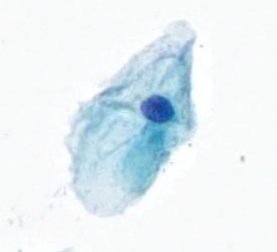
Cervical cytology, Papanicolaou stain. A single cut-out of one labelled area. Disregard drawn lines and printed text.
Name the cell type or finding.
Seen here: intermediate squamous cell(s) (category: normal cellular component).